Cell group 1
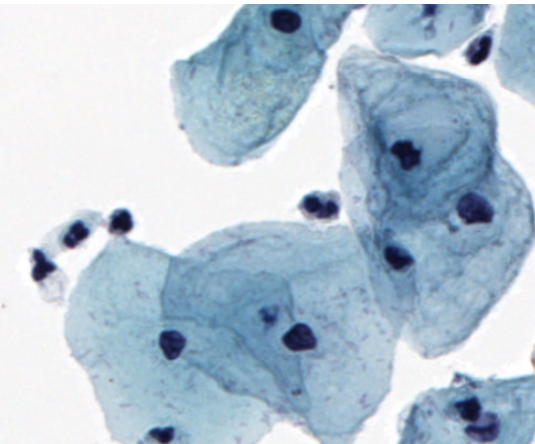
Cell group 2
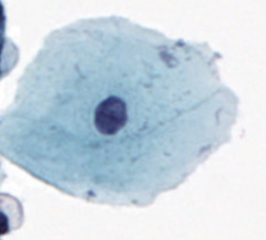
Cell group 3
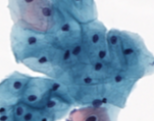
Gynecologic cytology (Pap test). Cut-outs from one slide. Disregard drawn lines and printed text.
Cell group 1: intermediate squamous cell(s)
Cell group 2: intermediate squamous cell(s)
Cell group 3: intermediate squamous cell(s)